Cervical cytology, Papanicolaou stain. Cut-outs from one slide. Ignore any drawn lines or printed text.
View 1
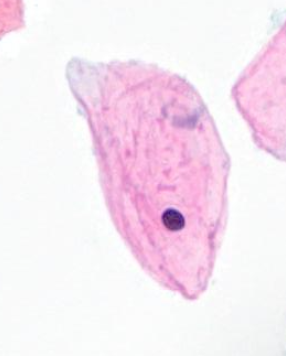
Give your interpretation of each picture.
Superficial squamous cell(s). Category: normal cellular component.
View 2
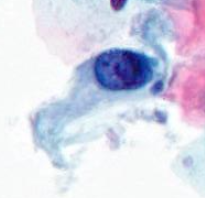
Endocervical glandular cell(s). Category: normal cellular component.
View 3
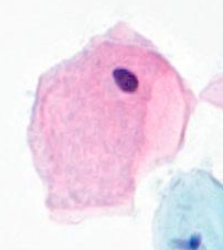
The finding here is superficial squamous cell(s).
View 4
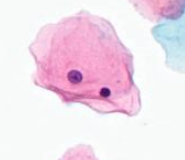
Interpretation: superficial squamous cell(s).
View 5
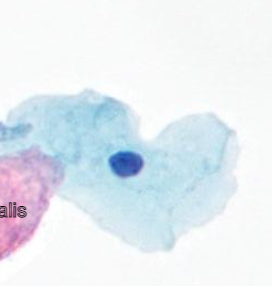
Intermediate squamous cell(s). Category: normal cellular component.
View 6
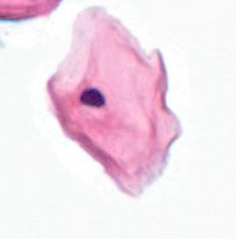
Interpretation: superficial squamous cell(s).
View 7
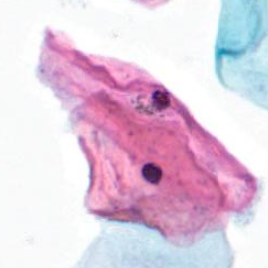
Interpretation: superficial squamous cell(s).
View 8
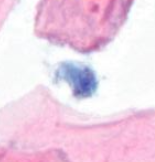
Interpretation: Trichomonas vaginalis.